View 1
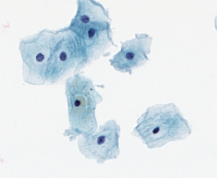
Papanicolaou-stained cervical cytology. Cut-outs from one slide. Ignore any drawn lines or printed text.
Read as intermediate squamous cell(s).
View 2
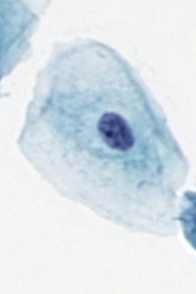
Intermediate squamous cell(s).
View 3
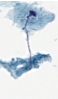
The finding here is Candida spp.
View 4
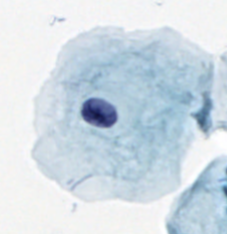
The finding here is intermediate squamous cell(s).
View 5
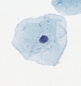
Interpretation: intermediate squamous cell(s).
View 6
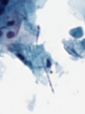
Read as Candida spp.
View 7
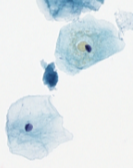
This shows superficial squamous cell(s).
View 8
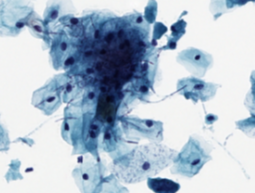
Candida spp.